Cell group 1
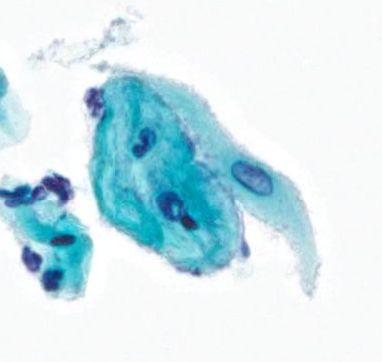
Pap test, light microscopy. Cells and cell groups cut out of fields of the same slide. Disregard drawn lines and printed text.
{"finding": "intermediate squamous cell(s)", "category": "normal cellular component"}
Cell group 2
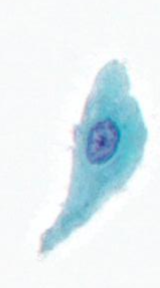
{"finding": "squamous metaplasia", "category": "non-neoplastic finding"}